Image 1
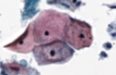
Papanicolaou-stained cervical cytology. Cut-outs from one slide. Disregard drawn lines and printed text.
Superficial squamous cell(s). Category: normal cellular component.
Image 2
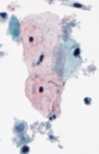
Seen here: superficial squamous cell(s) (category: normal cellular component).